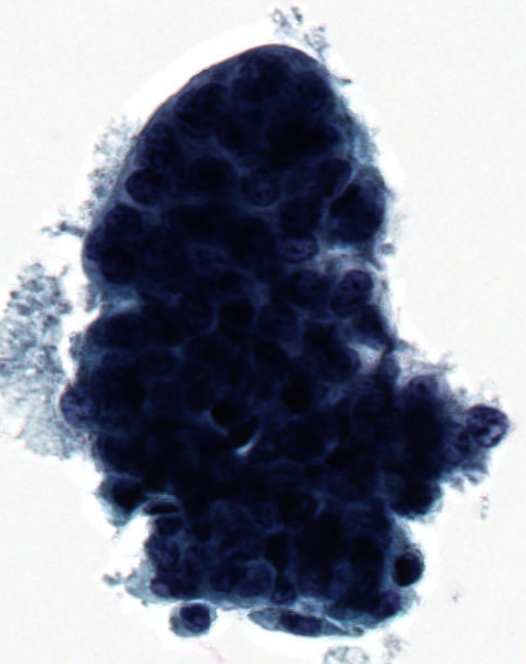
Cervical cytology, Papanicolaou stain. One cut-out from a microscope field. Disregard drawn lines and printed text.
Read as atypical glandular cells, favor neoplastic (AGC-FN).